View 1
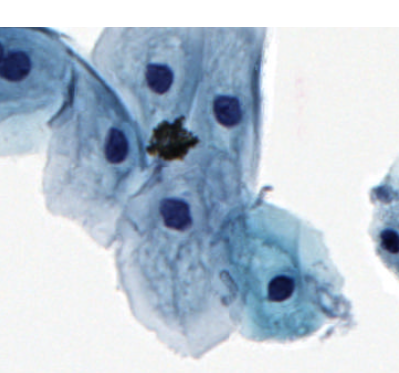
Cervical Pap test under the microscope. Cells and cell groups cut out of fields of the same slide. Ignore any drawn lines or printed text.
{"finding": "intermediate squamous cell(s)", "category": "normal cellular component"}
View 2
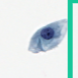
{"finding": "squamous cell(s) with repair", "category": "non-neoplastic finding"}
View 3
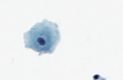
{"finding": "superficial squamous cell(s)", "category": "normal cellular component"}
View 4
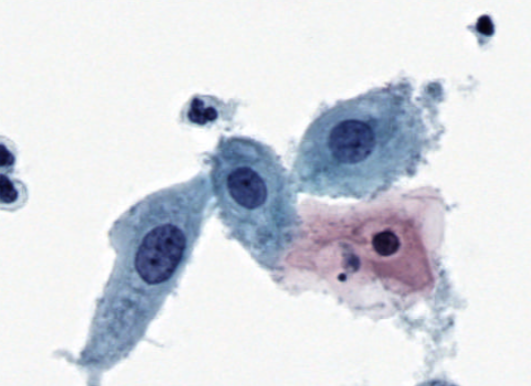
{"finding": "squamous metaplasia", "category": "non-neoplastic finding"}